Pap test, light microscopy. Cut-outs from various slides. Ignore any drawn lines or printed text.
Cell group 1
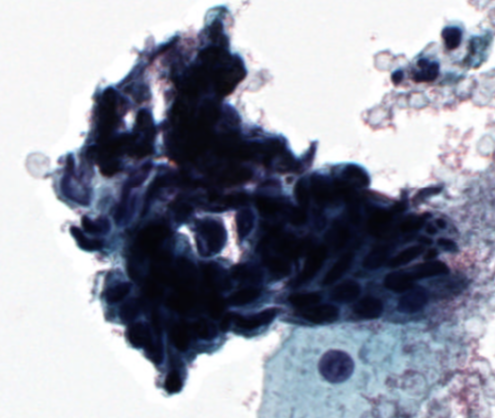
{"finding": "lower uterine segment cells", "category": "normal cellular component"}
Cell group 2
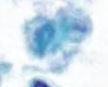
{"finding": "Trichomonas vaginalis", "category": "organism"}
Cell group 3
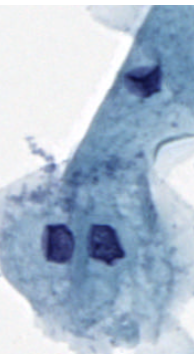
{"finding": "intermediate squamous cell(s)", "category": "normal cellular component"}